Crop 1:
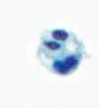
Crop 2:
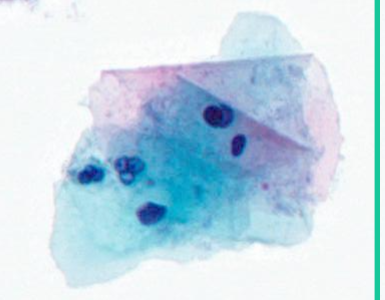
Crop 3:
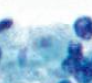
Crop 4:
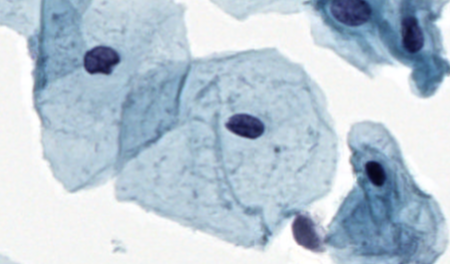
Cervical Pap test under the microscope.
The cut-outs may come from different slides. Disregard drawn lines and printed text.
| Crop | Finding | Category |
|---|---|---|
| 1 | neutrophil(s) | - |
| 2 | superficial squamous cell(s) | normal cellular component |
| 3 | Trichomonas vaginalis | organism |
| 4 | superficial squamous cell(s) | normal cellular component |